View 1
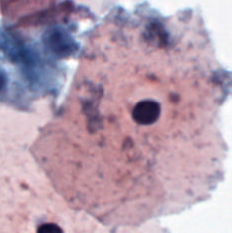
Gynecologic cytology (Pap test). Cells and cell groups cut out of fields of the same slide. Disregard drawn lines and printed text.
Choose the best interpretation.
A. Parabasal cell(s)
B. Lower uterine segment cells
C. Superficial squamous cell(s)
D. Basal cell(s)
C. Superficial squamous cell(s)
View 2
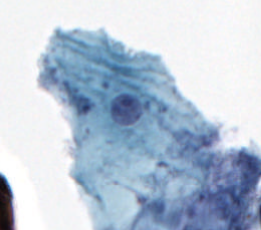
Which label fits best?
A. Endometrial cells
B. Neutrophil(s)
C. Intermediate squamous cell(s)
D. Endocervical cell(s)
C. Intermediate squamous cell(s)
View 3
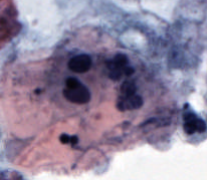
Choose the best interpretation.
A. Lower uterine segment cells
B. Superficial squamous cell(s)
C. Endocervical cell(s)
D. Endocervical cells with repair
B. Superficial squamous cell(s)